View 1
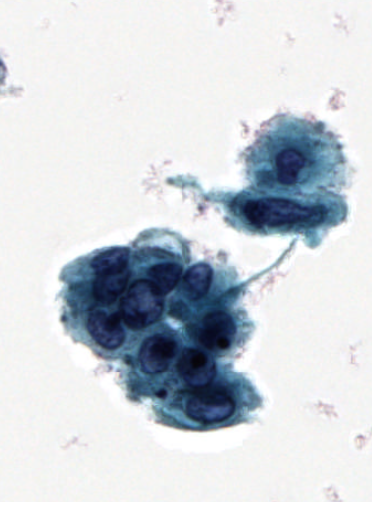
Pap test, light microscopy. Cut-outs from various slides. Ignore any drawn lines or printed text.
HSIL. Category: epithelial cell abnormality, squamous.
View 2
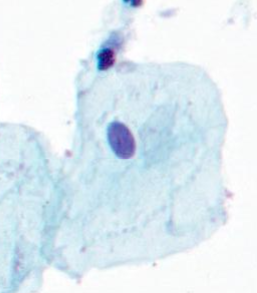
Read as intermediate squamous cell(s).
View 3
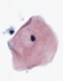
Interpretation: superficial squamous cell(s).
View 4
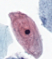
Superficial squamous cell(s).